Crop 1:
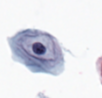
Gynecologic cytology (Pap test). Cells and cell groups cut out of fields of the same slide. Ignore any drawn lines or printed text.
Finding: low-grade squamous intraepithelial lesion (LSIL)
Category: epithelial cell abnormality, squamous
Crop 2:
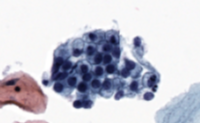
Finding: endocervical glandular cell(s)
Category: normal cellular component
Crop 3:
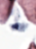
Finding: endocervical glandular cell(s)
Category: normal cellular component
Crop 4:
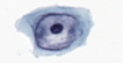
Finding: atypical squamous cells of undetermined significance (ASC-US)
Category: epithelial cell abnormality, squamous
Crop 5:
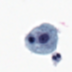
Finding: parabasal cell(s)
Category: normal cellular component
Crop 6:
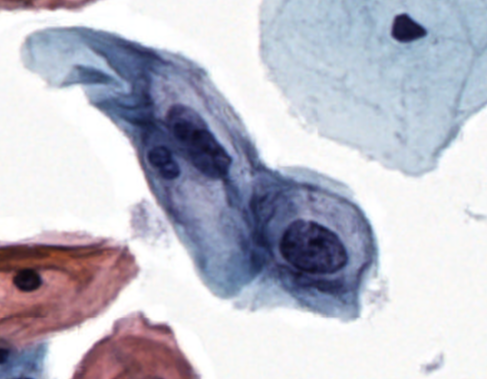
Finding: low-grade squamous intraepithelial lesion (LSIL)
Category: epithelial cell abnormality, squamous